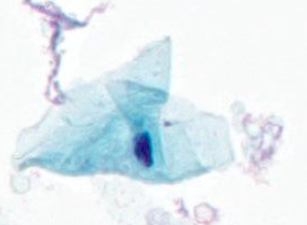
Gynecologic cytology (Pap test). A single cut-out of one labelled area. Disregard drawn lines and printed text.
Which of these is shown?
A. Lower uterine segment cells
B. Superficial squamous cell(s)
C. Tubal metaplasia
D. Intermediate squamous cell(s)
B. Superficial squamous cell(s)